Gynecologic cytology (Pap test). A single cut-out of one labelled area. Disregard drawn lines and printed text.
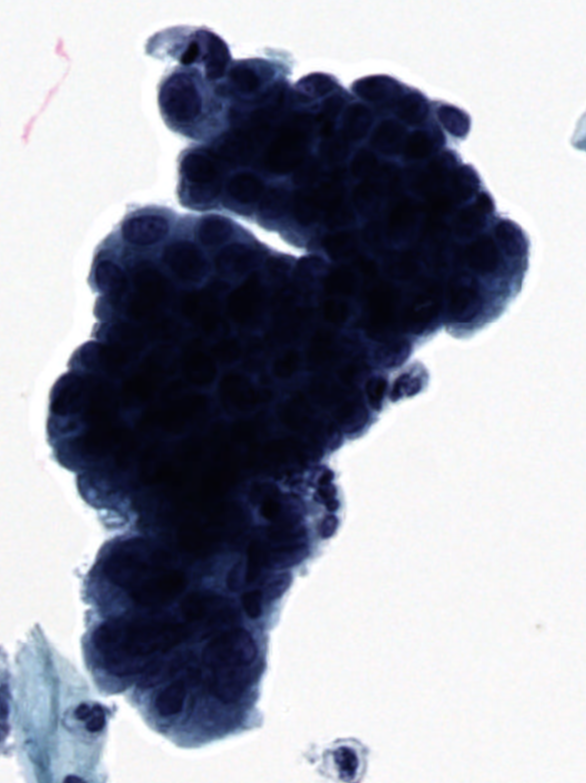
The finding here is endometrial cells.